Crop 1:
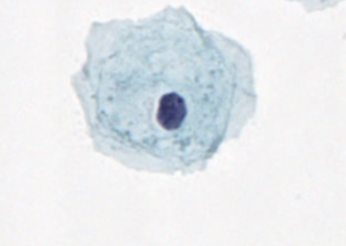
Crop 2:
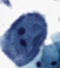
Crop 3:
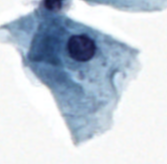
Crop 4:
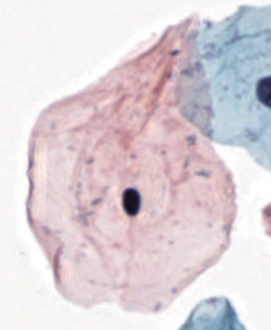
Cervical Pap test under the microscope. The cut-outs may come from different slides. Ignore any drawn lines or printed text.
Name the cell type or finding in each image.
Crop 1: intermediate squamous cell(s)
Crop 2: shift in flora suggestive of bacterial vaginosis
Crop 3: intermediate squamous cell(s)
Crop 4: superficial squamous cell(s)